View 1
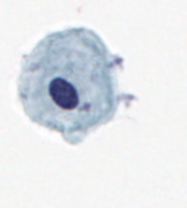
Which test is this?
Cervical cytology, Papanicolaou stain.
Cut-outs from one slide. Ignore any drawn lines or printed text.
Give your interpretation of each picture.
Parabasal cell(s).
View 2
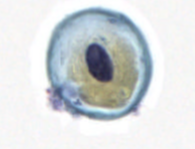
Seen here: parabasal cell(s) (category: normal cellular component).
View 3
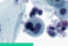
Read as high-grade squamous intraepithelial lesion (HSIL).
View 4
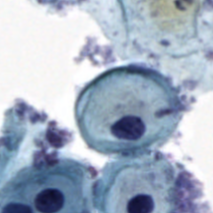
This shows parabasal cell(s).
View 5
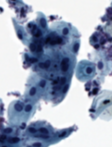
Interpretation: atypical squamous cells, cannot exclude HSIL (ASC-H).
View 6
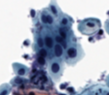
Atypical squamous cells, cannot exclude HSIL (ASC-H). Category: epithelial cell abnormality, squamous.